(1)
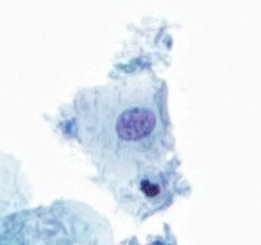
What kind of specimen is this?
Pap test, light microscopy.
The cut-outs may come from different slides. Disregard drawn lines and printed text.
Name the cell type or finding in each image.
Interpretation: intermediate squamous cell(s).
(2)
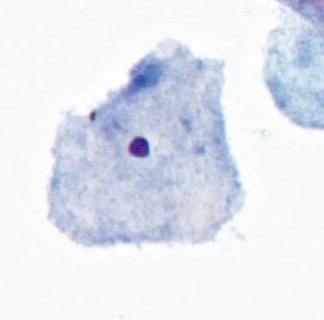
Gardnerella vaginalis (shift in flora suggestive of bacterial vaginosis).
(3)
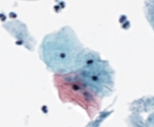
The finding here is superficial squamous cell(s).
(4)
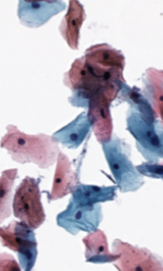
Fungal organisms morphologically consistent with Candida spp. Category: organism.
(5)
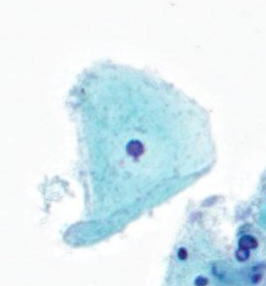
The finding here is superficial squamous cell(s).
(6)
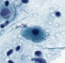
Parabasal cell(s).
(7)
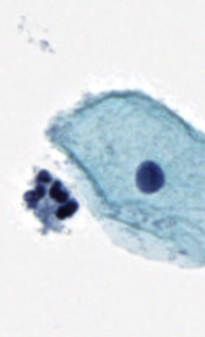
This shows intermediate squamous cell(s).
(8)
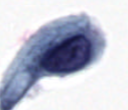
Read as atypical squamous cells, cannot exclude HSIL (ASC-H).